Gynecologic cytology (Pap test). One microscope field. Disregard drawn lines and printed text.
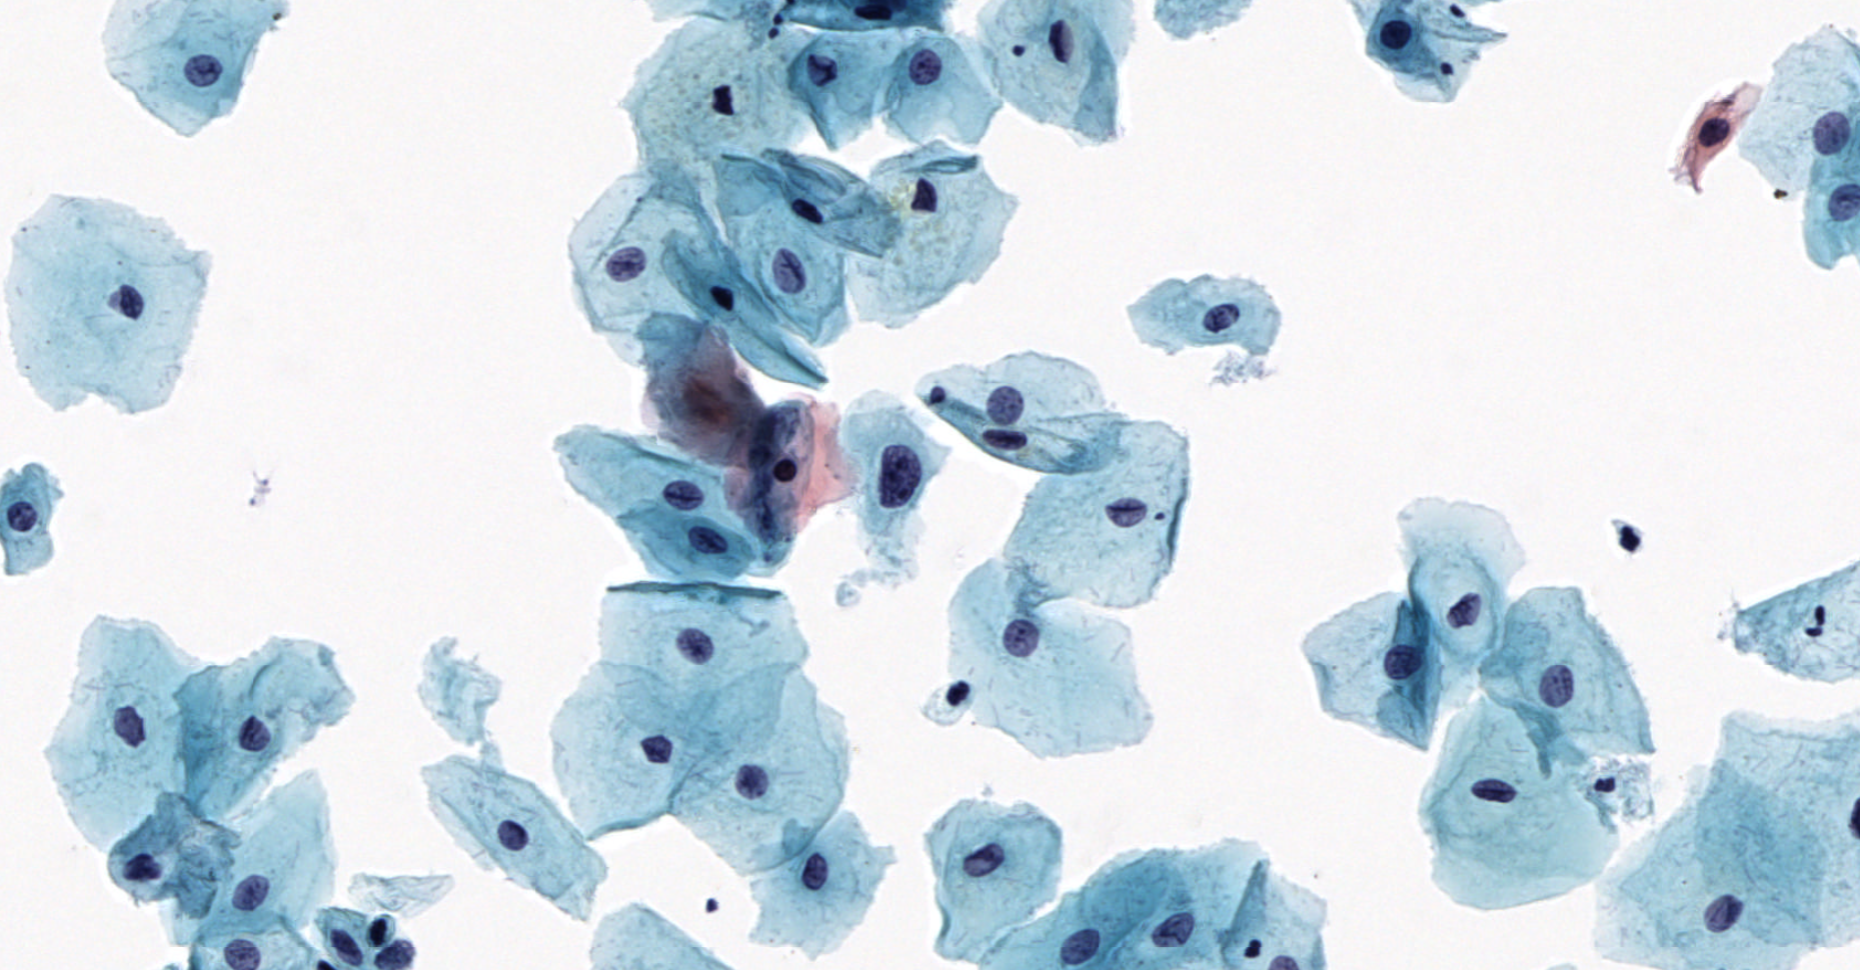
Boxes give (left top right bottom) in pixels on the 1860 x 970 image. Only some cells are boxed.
1. Intermediate squamous cell(s): (0 174 236 458)
2. Intermediate squamous cell(s): (44 0 323 163)
3. Intermediate squamous cell(s): (346 723 627 929)
4. LSIL: (793 354 987 577)
5. Intermediate squamous cell(s): (975 0 1180 151)
6. Intermediate squamous cell(s): (988 377 1278 628)
7. Intermediate squamous cell(s): (1086 224 1307 368)
8. Intermediate squamous cell(s): (1338 494 1682 889)